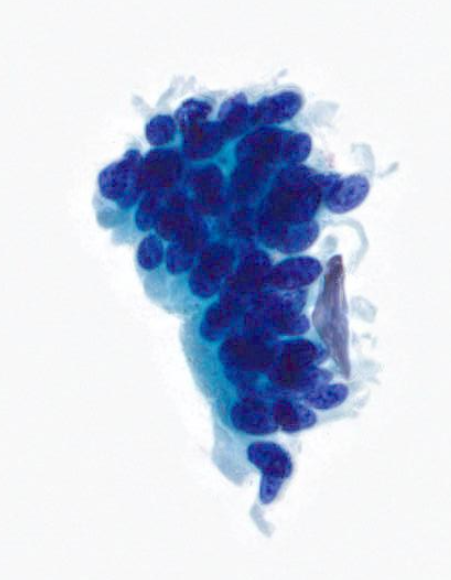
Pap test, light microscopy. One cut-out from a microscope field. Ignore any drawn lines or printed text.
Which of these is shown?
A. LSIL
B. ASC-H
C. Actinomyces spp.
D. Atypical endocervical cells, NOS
D. Atypical endocervical cells, NOS